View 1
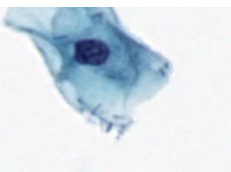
Pap test, light microscopy.
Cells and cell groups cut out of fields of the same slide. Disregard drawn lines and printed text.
Finding: intermediate squamous cell(s)
Category: normal cellular component
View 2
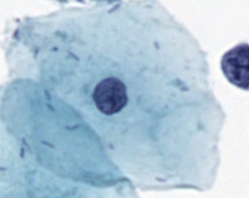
Finding: intermediate squamous cell(s)
Category: normal cellular component
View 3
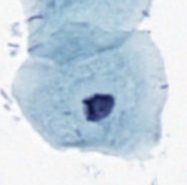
Finding: superficial squamous cell(s)
Category: normal cellular component
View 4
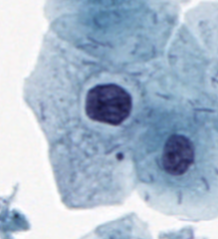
Finding: squamous cell(s) with a perinuclear halo
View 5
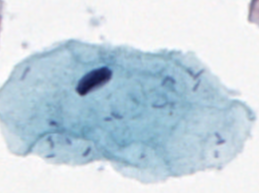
Finding: superficial squamous cell(s)
Category: normal cellular component
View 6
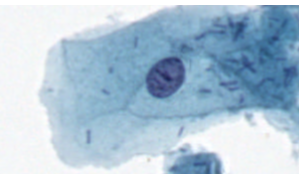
Finding: intermediate squamous cell(s)
Category: normal cellular component